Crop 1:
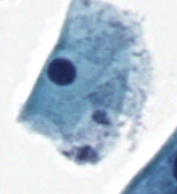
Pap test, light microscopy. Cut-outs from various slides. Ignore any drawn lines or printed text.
Superficial squamous cell(s).
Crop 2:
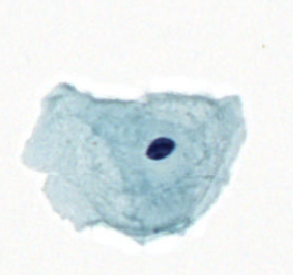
The finding here is intermediate squamous cell(s).
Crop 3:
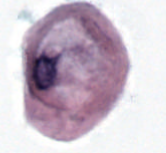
Interpretation: superficial squamous cell(s).
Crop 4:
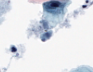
This shows Trichomonas vaginalis.
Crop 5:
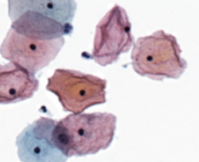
Interpretation: superficial squamous cell(s).
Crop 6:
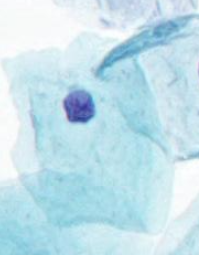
Superficial squamous cell(s).